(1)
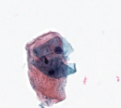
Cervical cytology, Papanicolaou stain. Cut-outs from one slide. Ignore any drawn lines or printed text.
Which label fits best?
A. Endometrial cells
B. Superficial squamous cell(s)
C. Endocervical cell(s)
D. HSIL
B. Superficial squamous cell(s)
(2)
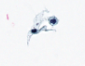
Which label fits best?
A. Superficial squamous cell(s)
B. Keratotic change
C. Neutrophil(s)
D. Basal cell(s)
C. Neutrophil(s)
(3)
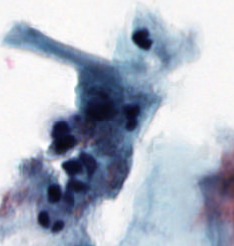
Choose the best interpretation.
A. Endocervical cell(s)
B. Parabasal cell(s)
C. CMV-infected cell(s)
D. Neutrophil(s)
D. Neutrophil(s)